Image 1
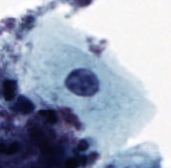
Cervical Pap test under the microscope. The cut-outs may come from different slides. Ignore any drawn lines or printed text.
Finding: intermediate squamous cell(s)
Category: normal cellular component
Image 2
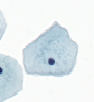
Finding: superficial squamous cell(s)
Category: normal cellular component
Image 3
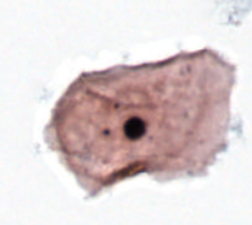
Finding: superficial squamous cell(s)
Category: normal cellular component
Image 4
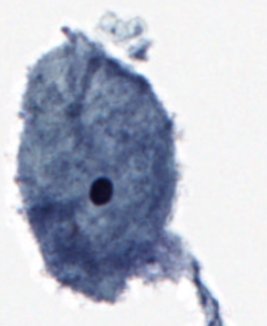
Finding: Gardnerella vaginalis (shift in flora suggestive of bacterial vaginosis)
Category: organism
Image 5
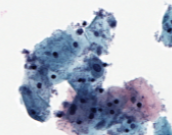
Finding: Gardnerella vaginalis (shift in flora suggestive of bacterial vaginosis)
Category: organism
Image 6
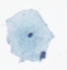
Finding: superficial squamous cell(s)
Category: normal cellular component